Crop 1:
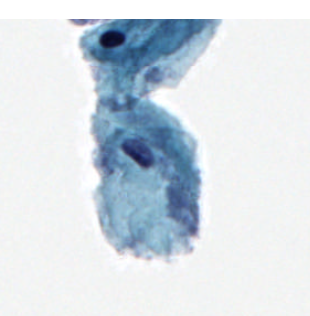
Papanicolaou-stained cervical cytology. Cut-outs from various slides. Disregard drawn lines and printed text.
Read as intermediate squamous cell(s).
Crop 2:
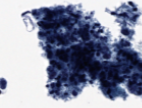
The finding here is polymorphonuclear neutrophil(s).
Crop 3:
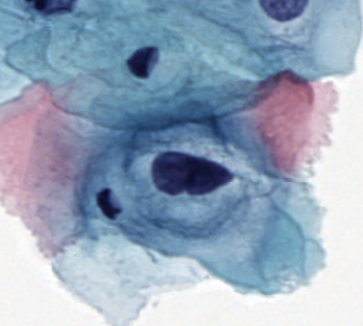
Read as low-grade squamous intraepithelial lesion (LSIL).
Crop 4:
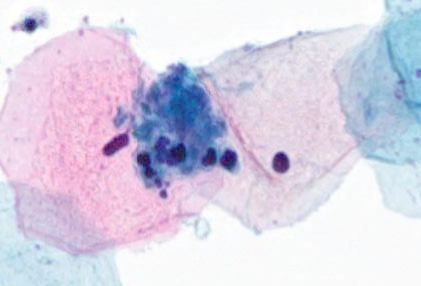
The finding here is superficial squamous cell(s).
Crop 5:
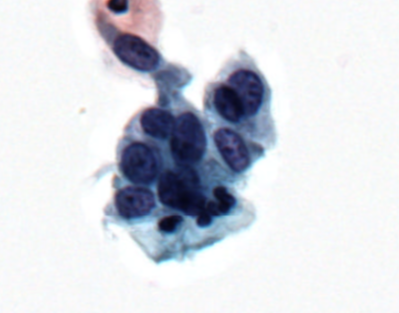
The finding here is high-grade squamous intraepithelial lesion (HSIL).
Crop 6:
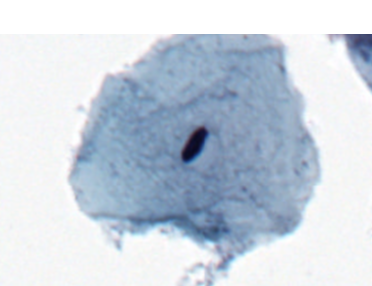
Read as superficial squamous cell(s).
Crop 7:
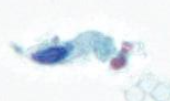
Read as squamous metaplasia.
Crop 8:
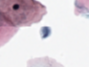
This shows Trichomonas vaginalis.